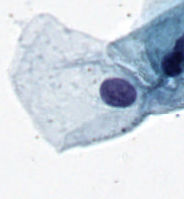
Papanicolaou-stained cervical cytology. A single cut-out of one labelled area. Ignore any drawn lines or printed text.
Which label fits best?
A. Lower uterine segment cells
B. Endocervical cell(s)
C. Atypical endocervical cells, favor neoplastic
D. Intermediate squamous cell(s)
D. Intermediate squamous cell(s)